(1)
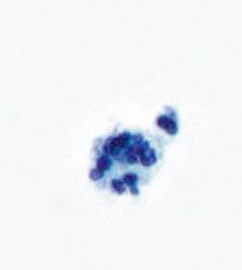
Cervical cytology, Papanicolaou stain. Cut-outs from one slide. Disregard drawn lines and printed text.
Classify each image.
Read as neutrophil(s).
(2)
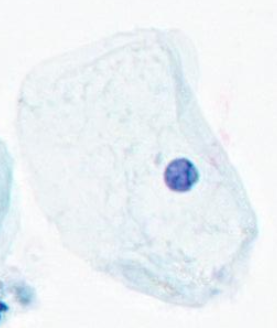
Read as intermediate squamous cell(s).
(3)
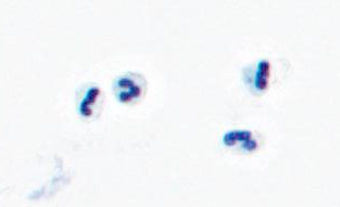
Interpretation: neutrophil(s).
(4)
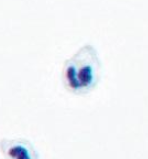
Interpretation: neutrophil(s).